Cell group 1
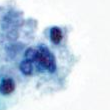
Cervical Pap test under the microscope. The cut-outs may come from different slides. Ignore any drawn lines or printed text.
This shows polymorphonuclear neutrophil(s).
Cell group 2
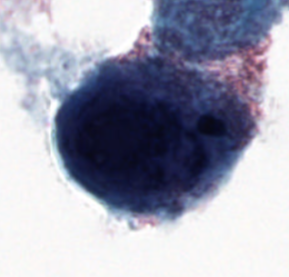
Cellular changes consistent with herpes simplex virus. Category: organism.
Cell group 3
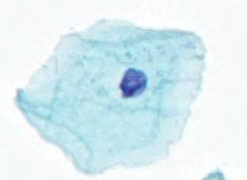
Intermediate squamous cell(s).
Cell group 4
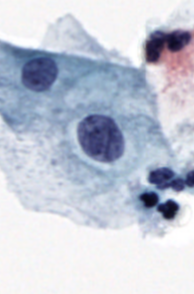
Read as intermediate squamous cell(s).